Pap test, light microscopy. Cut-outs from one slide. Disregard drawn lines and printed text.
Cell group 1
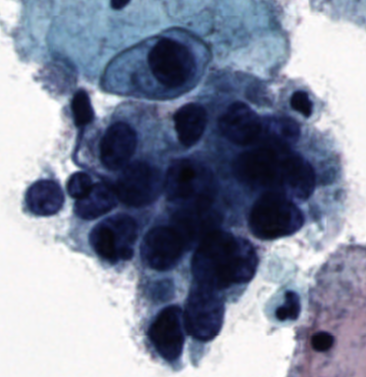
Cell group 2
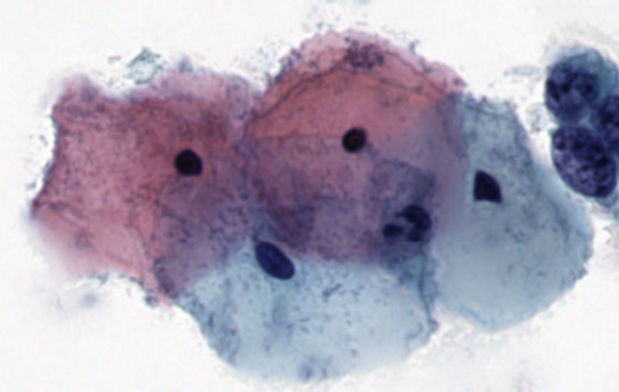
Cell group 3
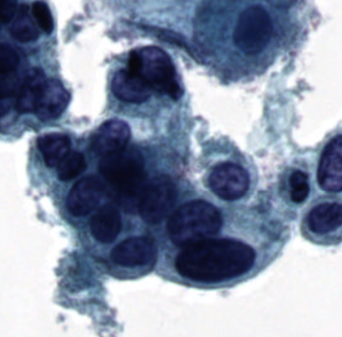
{"cell_group_1": "adenocarcinoma in situ", "cell_group_2": "superficial squamous cell(s)", "cell_group_3": "atypical endocervical cells, favor neoplastic"}